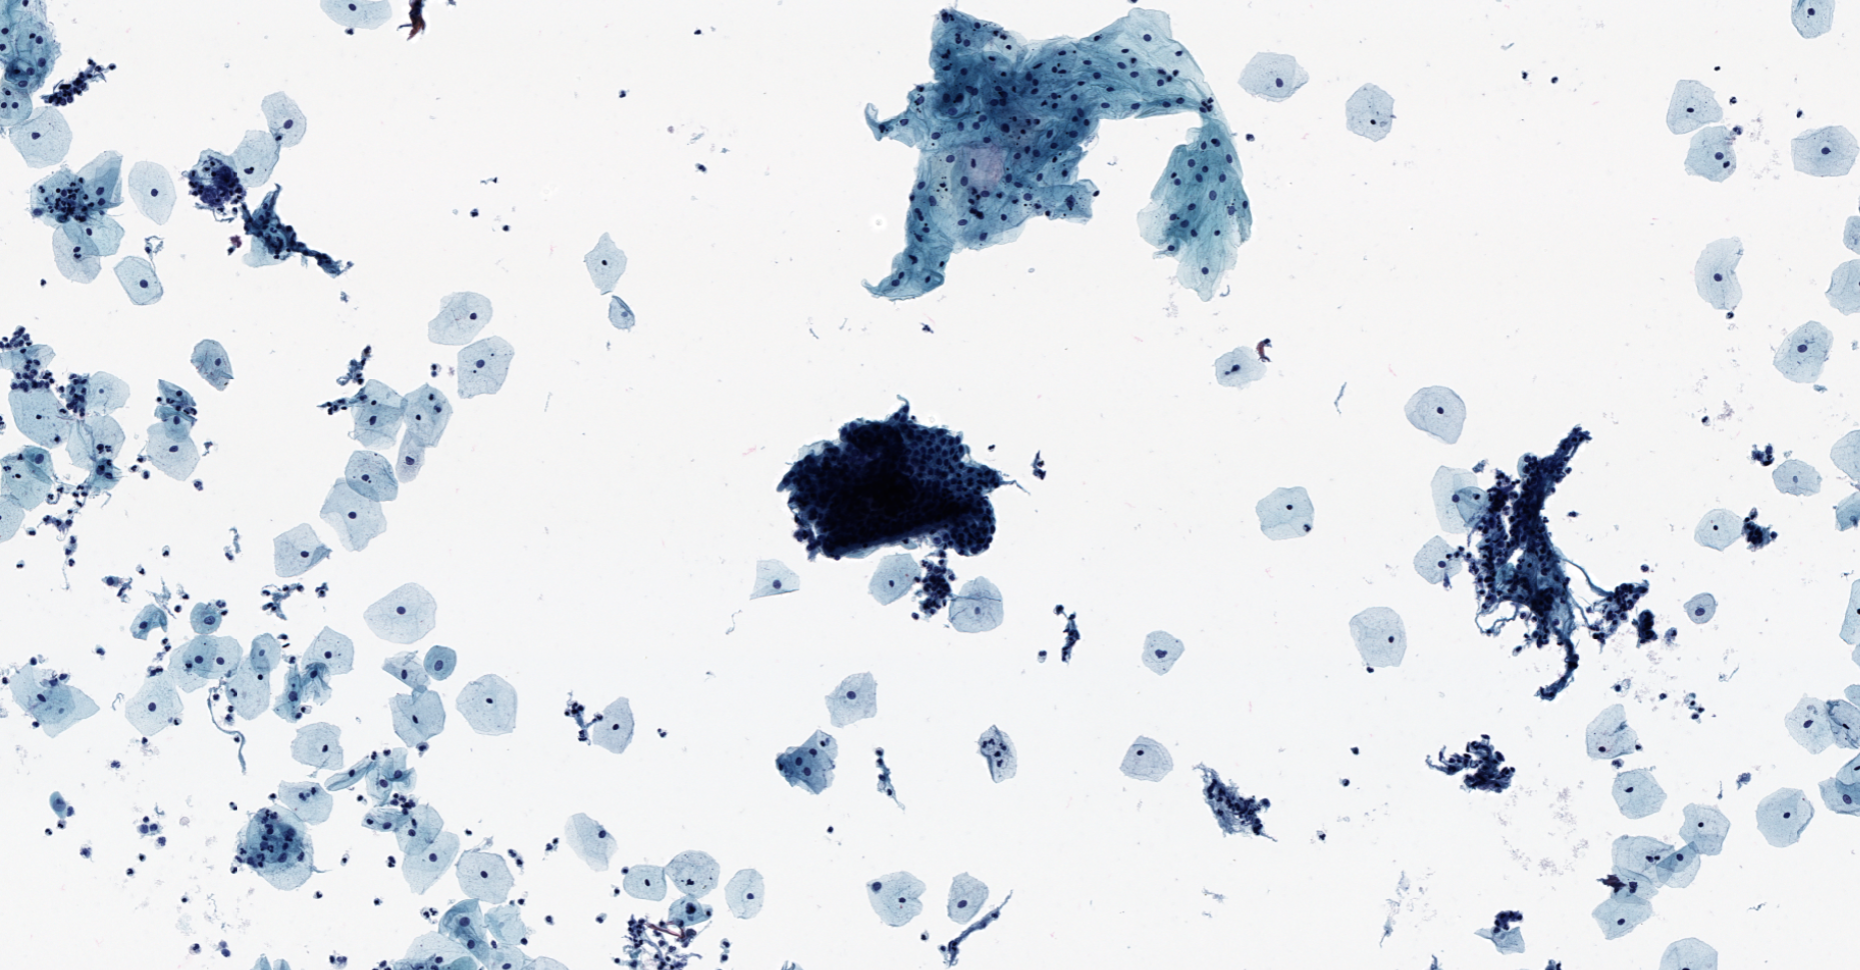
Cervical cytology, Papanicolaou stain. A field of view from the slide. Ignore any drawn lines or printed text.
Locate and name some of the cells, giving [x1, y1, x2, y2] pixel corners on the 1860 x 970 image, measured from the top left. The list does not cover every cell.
- [112, 846, 155, 884]: neutrophil(s)
- [498, 829, 566, 875]: neutrophil(s)
- [1034, 601, 1103, 682]: neutrophil(s)